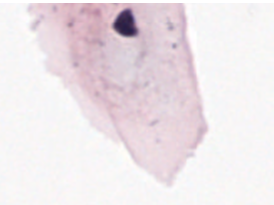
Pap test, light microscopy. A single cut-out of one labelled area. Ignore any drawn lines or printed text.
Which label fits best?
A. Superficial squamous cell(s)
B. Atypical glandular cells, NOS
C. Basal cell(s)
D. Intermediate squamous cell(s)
A. Superficial squamous cell(s)